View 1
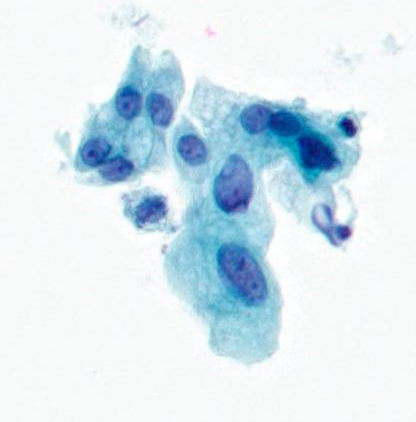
Gynecologic cytology (Pap test).
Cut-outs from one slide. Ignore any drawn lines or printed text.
The finding here is squamous metaplasia.
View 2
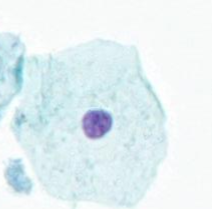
This shows intermediate squamous cell(s).
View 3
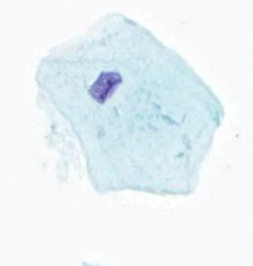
The finding here is intermediate squamous cell(s).
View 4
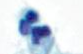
The finding here is neutrophil(s).
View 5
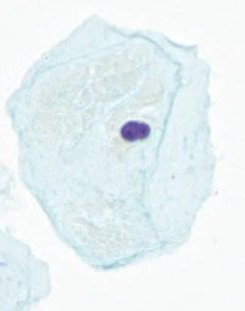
This shows superficial squamous cell(s).
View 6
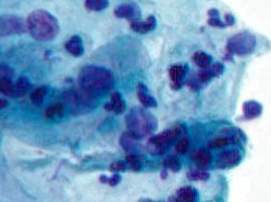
The finding here is atypical glandular cells, favor neoplastic.
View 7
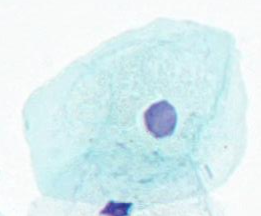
Interpretation: intermediate squamous cell(s).
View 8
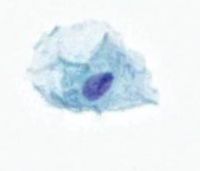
Seen here: intermediate squamous cell(s) (category: normal cellular component).